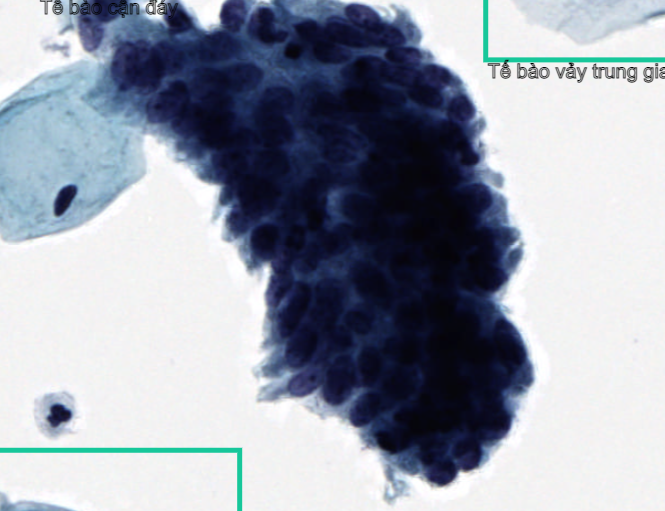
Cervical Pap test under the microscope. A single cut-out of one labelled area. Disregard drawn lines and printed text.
This shows endocervical glandular cell(s).